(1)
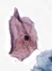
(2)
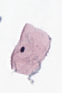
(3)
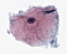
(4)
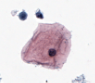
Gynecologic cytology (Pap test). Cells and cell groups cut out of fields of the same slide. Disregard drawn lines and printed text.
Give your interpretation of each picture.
Image 1: superficial squamous cell(s)
Image 2: superficial squamous cell(s)
Image 3: superficial squamous cell(s)
Image 4: superficial squamous cell(s)